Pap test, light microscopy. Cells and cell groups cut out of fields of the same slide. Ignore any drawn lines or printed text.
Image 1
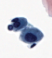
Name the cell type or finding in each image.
Interpretation: HSIL.
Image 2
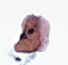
The finding here is superficial squamous cell(s).
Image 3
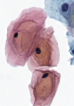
Interpretation: superficial squamous cell(s).
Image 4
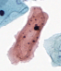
Superficial squamous cell(s). Category: normal cellular component.
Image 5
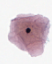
Superficial squamous cell(s).
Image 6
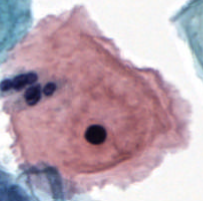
Interpretation: superficial squamous cell(s).
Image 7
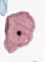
Interpretation: superficial squamous cell(s).
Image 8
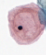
Read as superficial squamous cell(s).